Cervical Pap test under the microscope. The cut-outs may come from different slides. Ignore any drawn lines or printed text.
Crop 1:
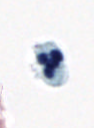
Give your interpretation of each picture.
Read as polymorphonuclear neutrophil(s).
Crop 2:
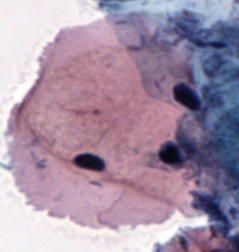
Read as superficial squamous cell(s).
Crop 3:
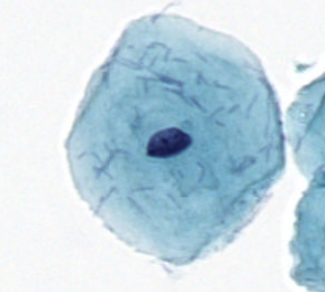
Interpretation: intermediate squamous cell(s).